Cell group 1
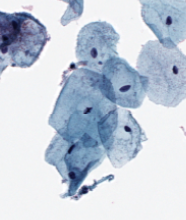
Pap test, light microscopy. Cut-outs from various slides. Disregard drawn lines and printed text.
Intermediate squamous cell(s).
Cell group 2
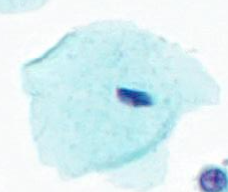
Seen here: intermediate squamous cell(s) (category: normal cellular component).
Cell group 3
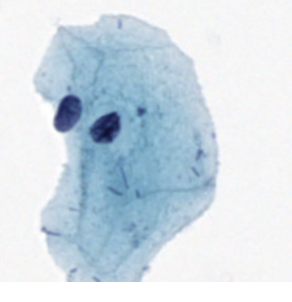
Interpretation: intermediate squamous cell(s).
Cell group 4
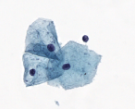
Superficial squamous cell(s). Category: normal cellular component.
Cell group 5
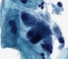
Endocervical cell(s).
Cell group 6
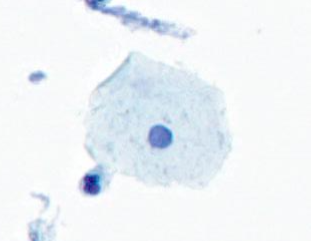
Superficial squamous cell(s). Category: normal cellular component.